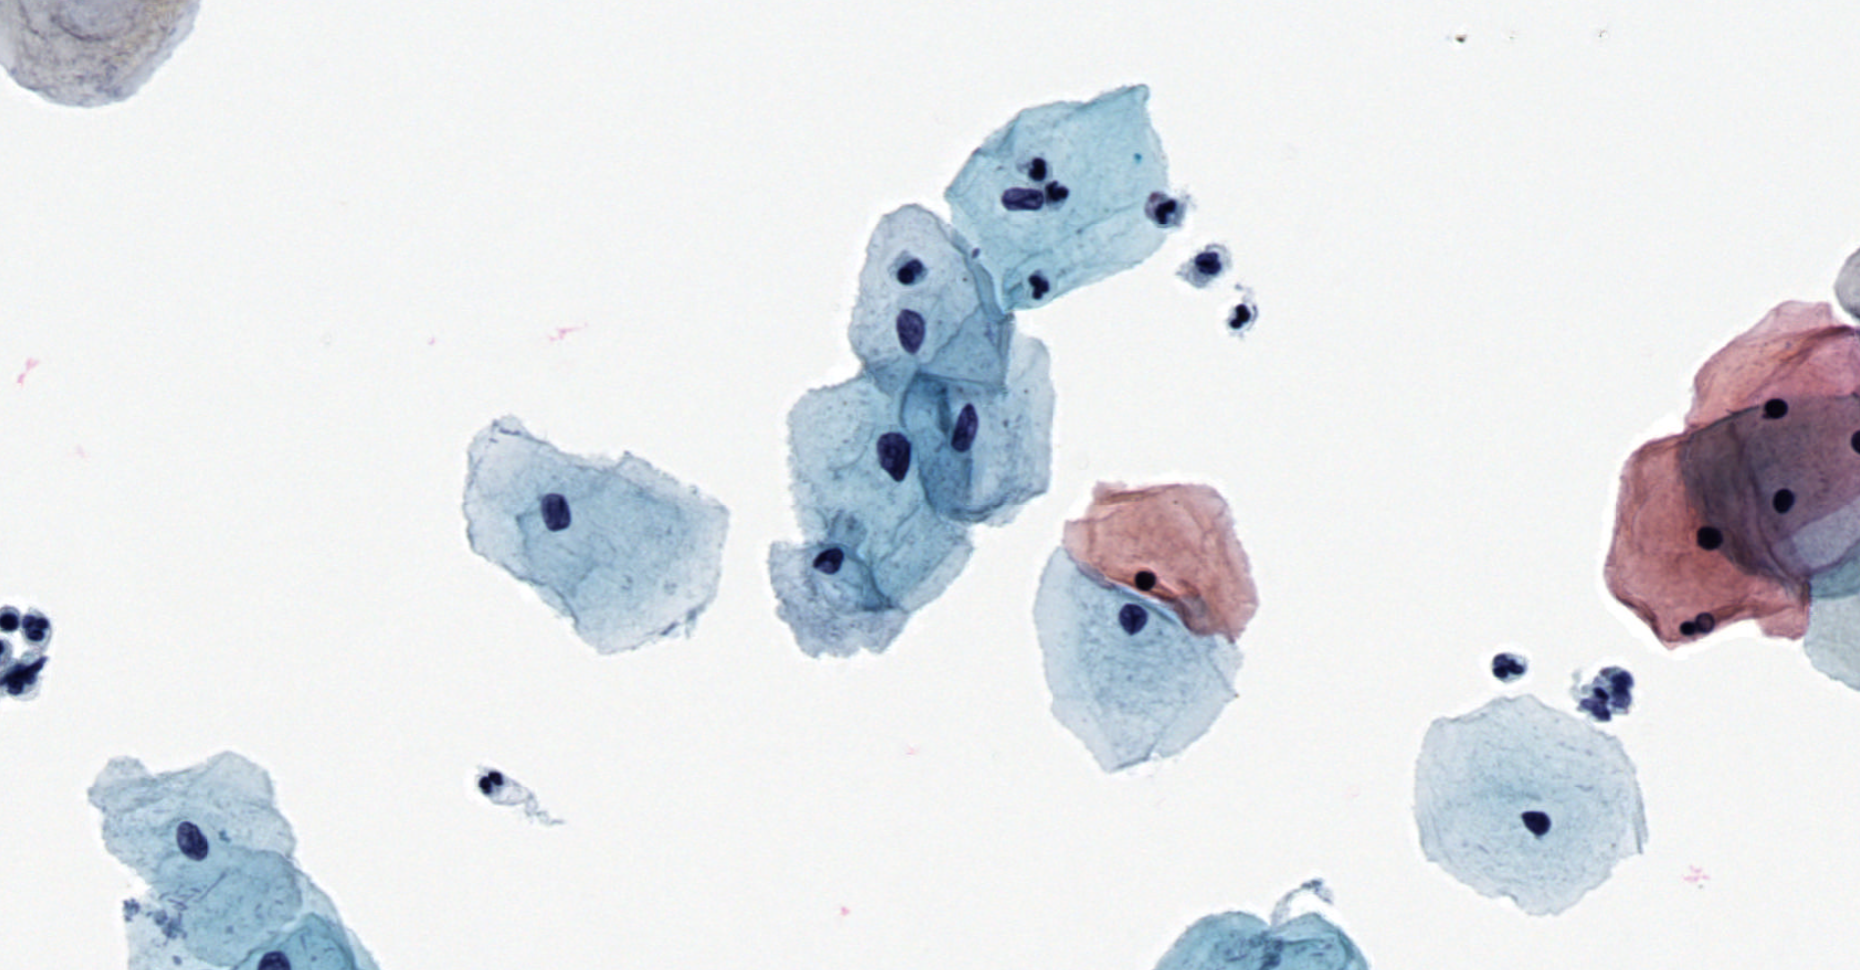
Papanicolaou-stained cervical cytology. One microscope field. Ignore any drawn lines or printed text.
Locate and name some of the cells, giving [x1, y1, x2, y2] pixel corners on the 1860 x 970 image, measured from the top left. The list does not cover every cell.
Intermediate squamous cell(s) at [312, 375, 734, 676]
Intermediate squamous cell(s) at [666, 250, 1125, 641]
Superficial squamous cell(s) at [1340, 678, 1724, 958]
Superficial squamous cell(s) at [1514, 313, 1860, 643]